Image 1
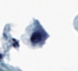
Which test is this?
Cervical cytology, Papanicolaou stain.
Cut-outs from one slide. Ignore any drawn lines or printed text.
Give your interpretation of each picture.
Interpretation: LSIL.
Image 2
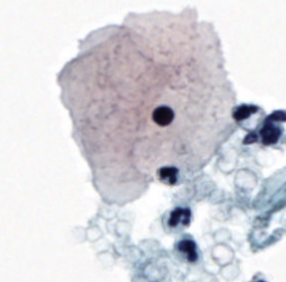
This shows superficial squamous cell(s).
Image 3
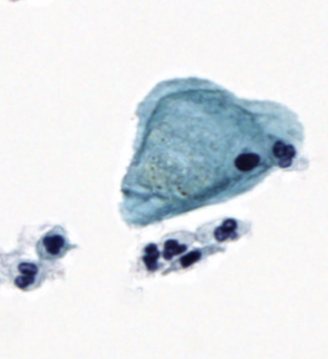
The finding here is intermediate squamous cell(s).
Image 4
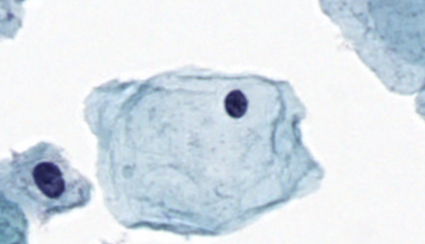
This shows superficial squamous cell(s).
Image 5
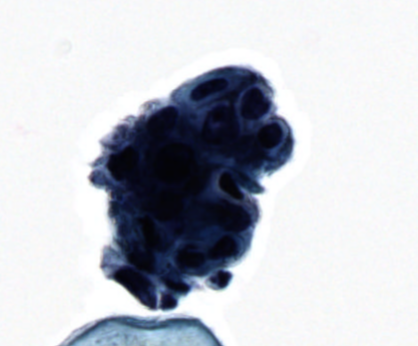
LSIL. Category: epithelial cell abnormality, squamous.
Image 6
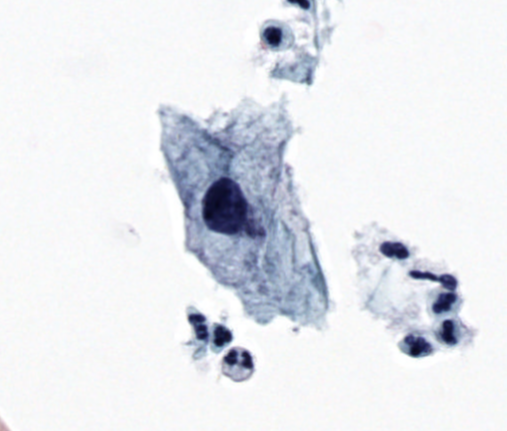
Seen here: LSIL (category: epithelial cell abnormality, squamous).